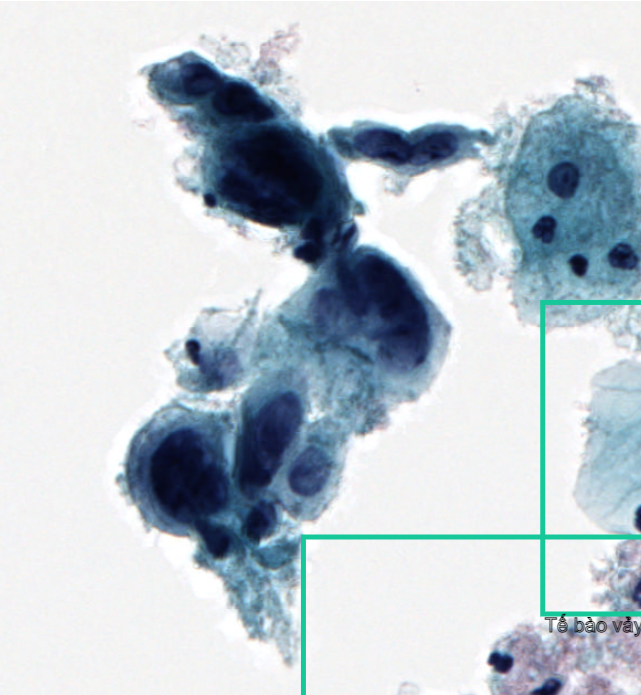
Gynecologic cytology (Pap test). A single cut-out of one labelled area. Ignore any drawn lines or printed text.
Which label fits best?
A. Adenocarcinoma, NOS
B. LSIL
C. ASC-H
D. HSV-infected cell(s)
D. HSV-infected cell(s)